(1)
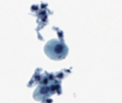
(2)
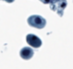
Pap test, light microscopy.
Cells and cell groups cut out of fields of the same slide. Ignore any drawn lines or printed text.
{"image_1": "squamous metaplasia", "image_2": "squamous metaplasia"}